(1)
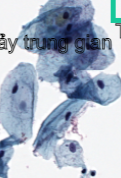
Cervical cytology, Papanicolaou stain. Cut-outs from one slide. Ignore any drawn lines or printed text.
Finding: intermediate squamous cell(s)
Category: normal cellular component
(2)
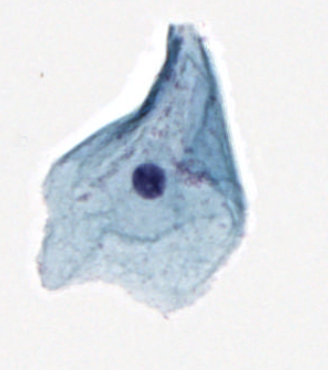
Finding: intermediate squamous cell(s)
Category: normal cellular component
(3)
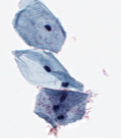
Finding: intermediate squamous cell(s)
Category: normal cellular component
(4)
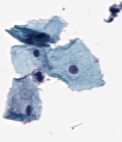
Finding: intermediate squamous cell(s)
Category: normal cellular component